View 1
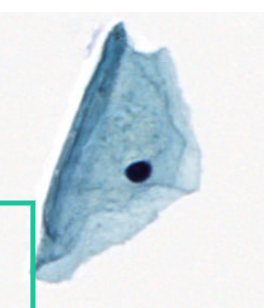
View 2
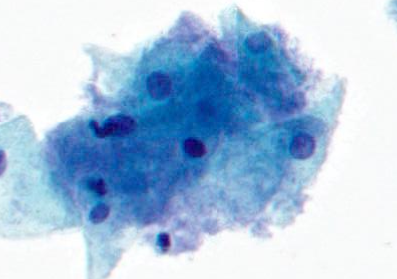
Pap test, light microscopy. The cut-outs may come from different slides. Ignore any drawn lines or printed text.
View 1: superficial squamous cell(s)
View 2: shift in flora suggestive of bacterial vaginosis